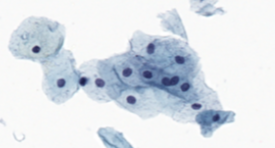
Gynecologic cytology (Pap test).
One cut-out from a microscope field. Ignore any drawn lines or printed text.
{"finding": "intermediate squamous cell(s)", "category": "normal cellular component"}